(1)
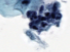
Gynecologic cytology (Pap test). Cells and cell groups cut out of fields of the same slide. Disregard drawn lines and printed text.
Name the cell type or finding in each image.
Read as polymorphonuclear neutrophil(s).
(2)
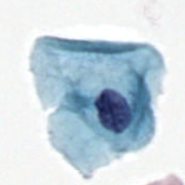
The finding here is intermediate squamous cell(s).
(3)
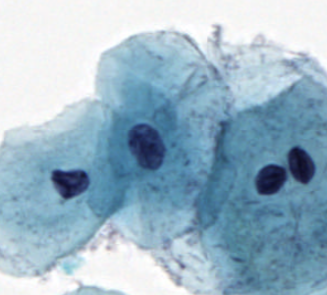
Interpretation: intermediate squamous cell(s).
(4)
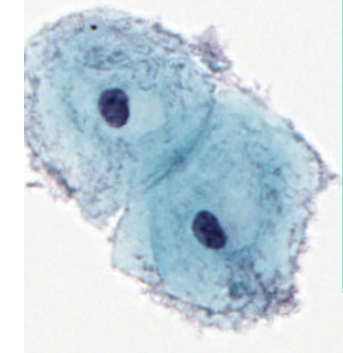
This shows shift in flora suggestive of bacterial vaginosis.
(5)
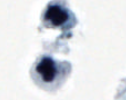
Read as polymorphonuclear neutrophil(s).
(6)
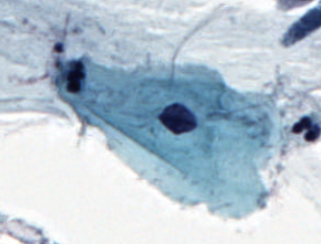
The finding here is intermediate squamous cell(s).